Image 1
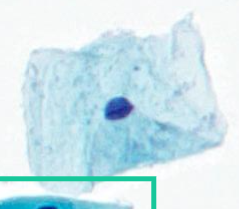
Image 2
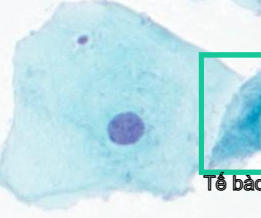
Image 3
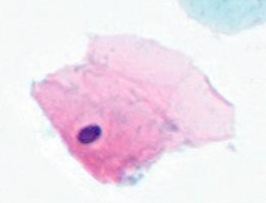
Cervical Pap test under the microscope.
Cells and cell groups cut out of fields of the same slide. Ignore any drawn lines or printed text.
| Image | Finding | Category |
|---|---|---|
| 1 | intermediate squamous cell(s) | normal cellular component |
| 2 | intermediate squamous cell(s) | normal cellular component |
| 3 | superficial squamous cell(s) | normal cellular component |